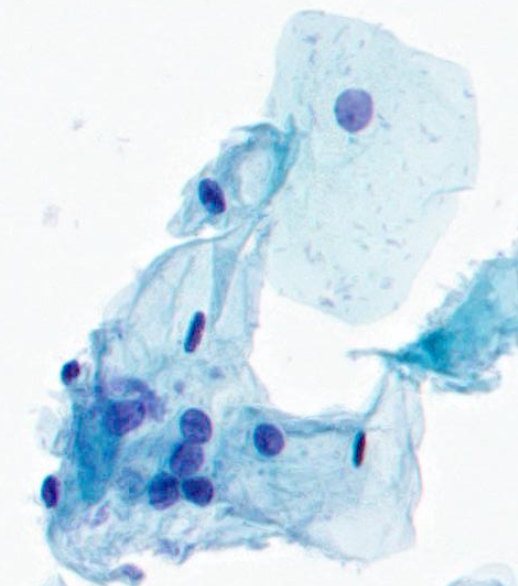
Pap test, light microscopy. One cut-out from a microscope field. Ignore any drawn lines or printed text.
Interpretation: intermediate squamous cell(s).